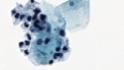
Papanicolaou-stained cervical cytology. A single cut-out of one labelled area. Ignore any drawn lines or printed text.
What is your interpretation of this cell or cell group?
Read as neutrophil(s).